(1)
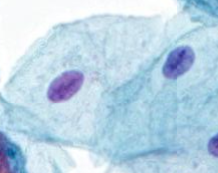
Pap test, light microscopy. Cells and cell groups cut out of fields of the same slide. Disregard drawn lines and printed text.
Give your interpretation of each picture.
Read as intermediate squamous cell(s).
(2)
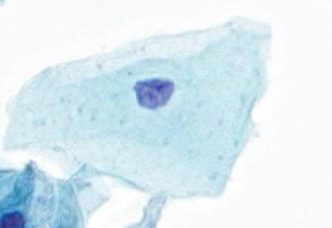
Read as intermediate squamous cell(s).
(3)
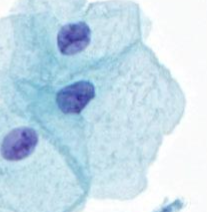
Interpretation: intermediate squamous cell(s).